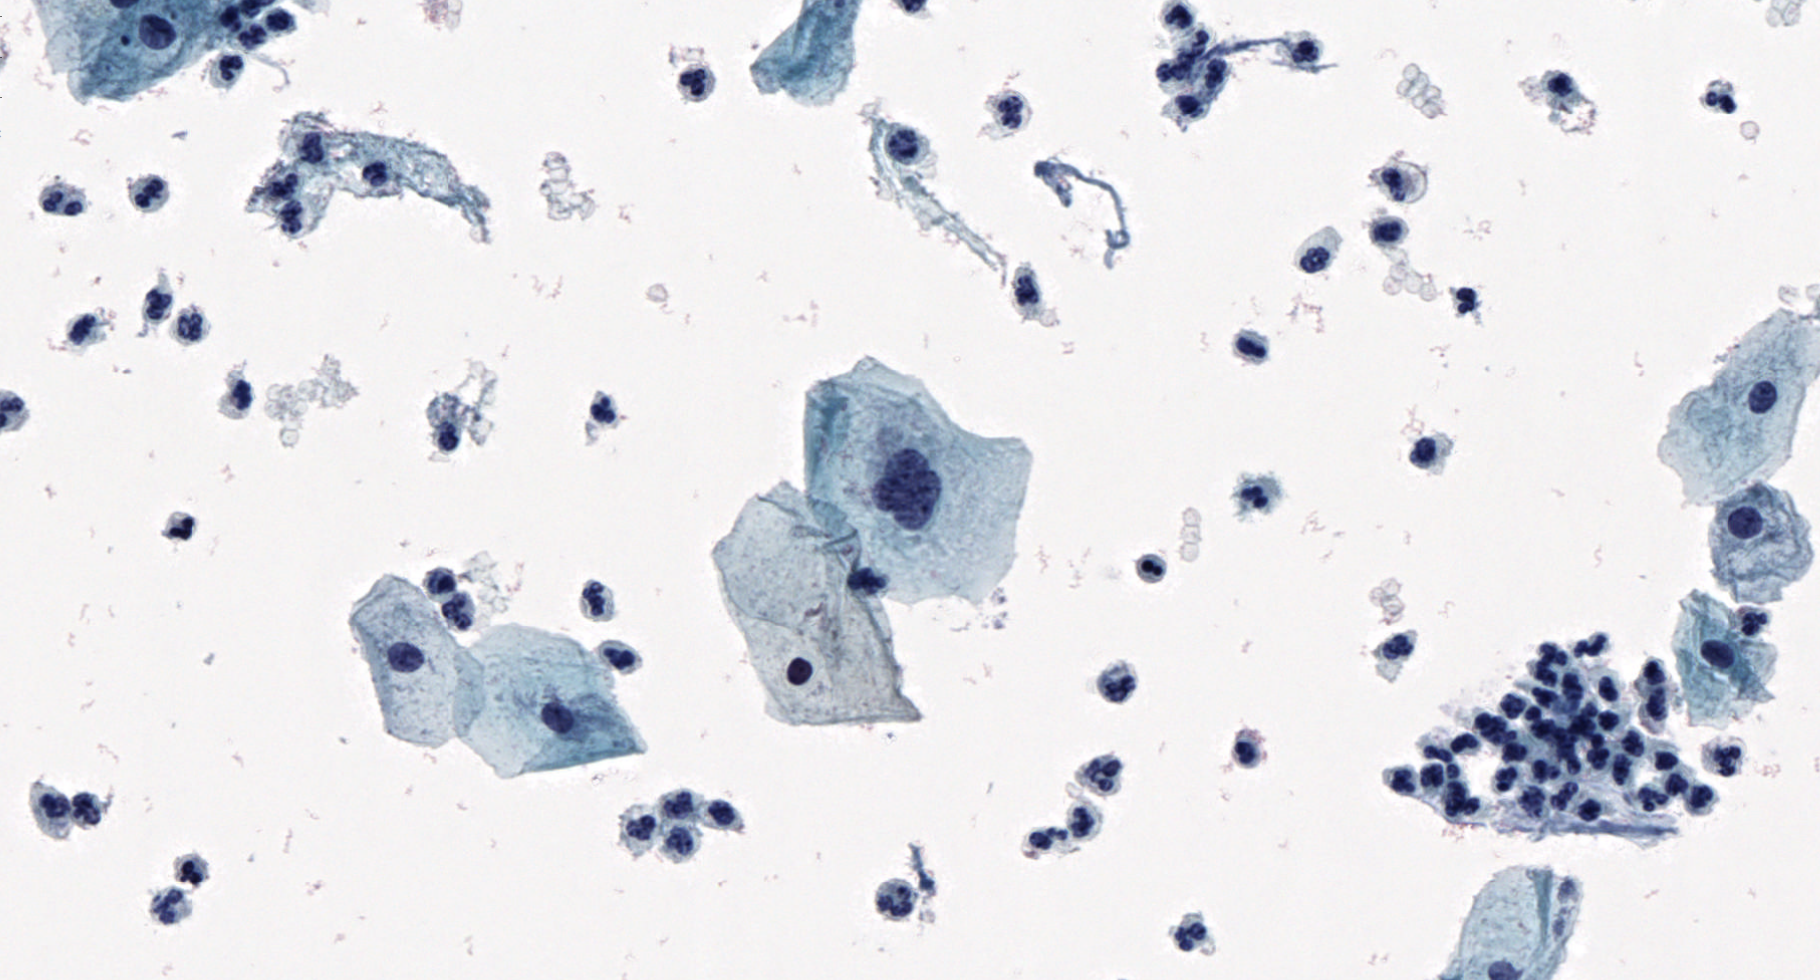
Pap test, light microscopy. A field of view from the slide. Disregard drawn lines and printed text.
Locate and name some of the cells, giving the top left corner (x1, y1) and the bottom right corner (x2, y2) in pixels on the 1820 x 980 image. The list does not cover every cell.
Polymorphonuclear neutrophil(s) at x1=11, y1=746, x2=331, y2=962
Polymorphonuclear neutrophil(s) at x1=30, y1=162, x2=271, y2=566
Polymorphonuclear neutrophil(s) at x1=248, y1=104, x2=549, y2=256
Intermediate squamous cell(s) at x1=327, y1=525, x2=641, y2=795
ASC-US at x1=806, y1=314, x2=1067, y2=594
Polymorphonuclear neutrophil(s) at x1=851, y1=57, x2=1108, y2=307
Polymorphonuclear neutrophil(s) at x1=1022, y1=728, x2=1272, y2=944
Polymorphonuclear neutrophil(s) at x1=1108, y1=25, x2=1330, y2=132
Polymorphonuclear neutrophil(s) at x1=1375, y1=617, x2=1704, y2=833
Intermediate squamous cell(s) at x1=1593, y1=237, x2=1820, y2=487